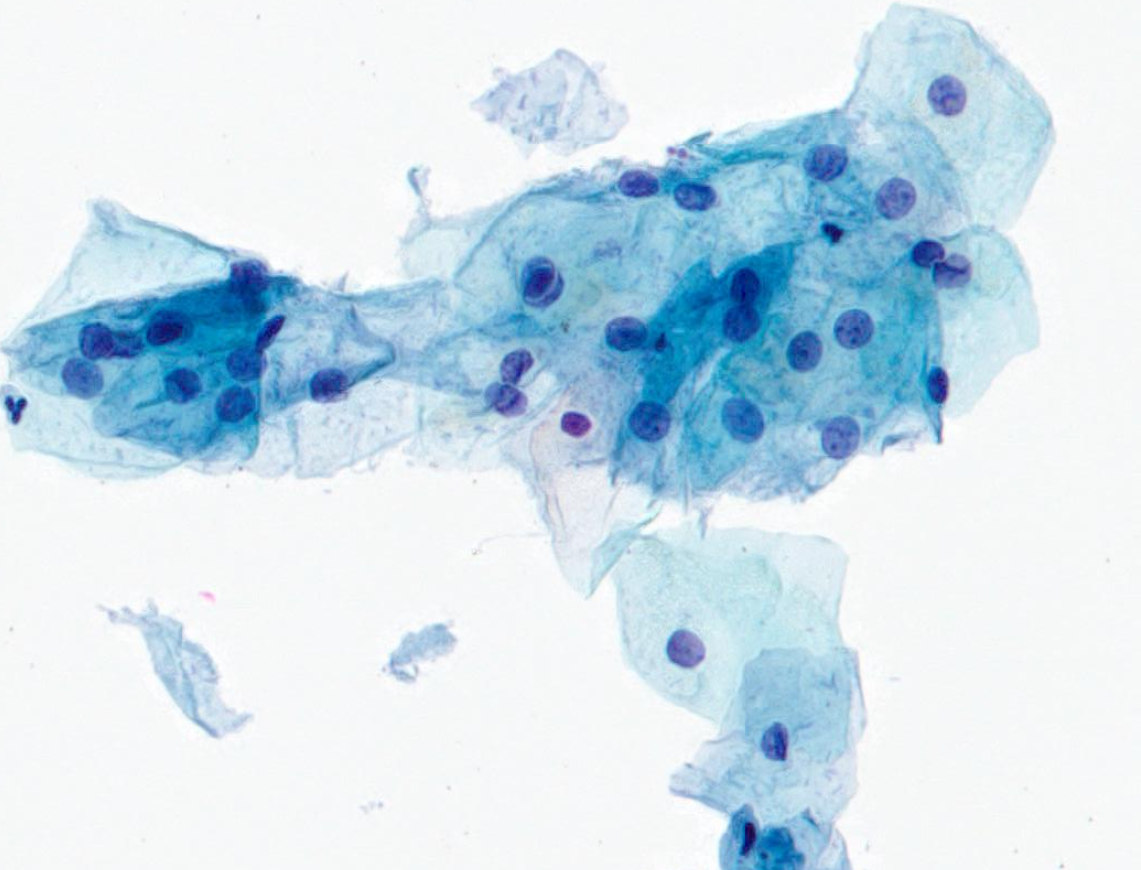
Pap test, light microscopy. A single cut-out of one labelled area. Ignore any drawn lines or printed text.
Finding: intermediate squamous cell(s)
Category: normal cellular component